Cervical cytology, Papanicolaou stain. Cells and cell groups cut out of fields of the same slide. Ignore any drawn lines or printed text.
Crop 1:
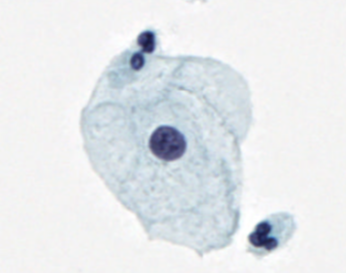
Intermediate squamous cell(s).
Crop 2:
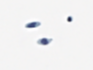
Endocervical glandular cell(s). Category: normal cellular component.